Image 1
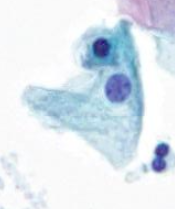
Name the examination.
Pap test, light microscopy.
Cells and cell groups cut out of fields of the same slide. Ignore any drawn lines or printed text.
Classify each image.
ASC-US.
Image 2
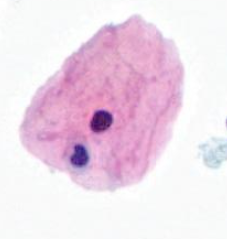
The finding here is superficial squamous cell(s).
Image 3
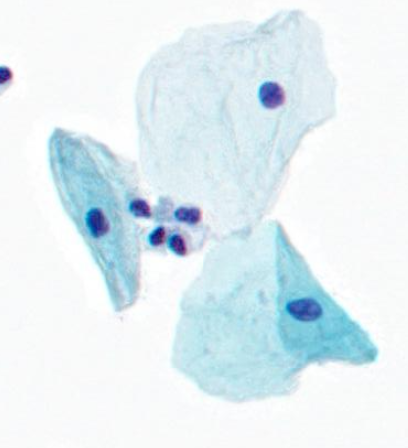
Seen here: intermediate squamous cell(s) (category: normal cellular component).
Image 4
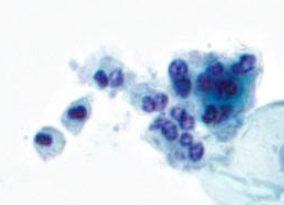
This shows neutrophil(s).
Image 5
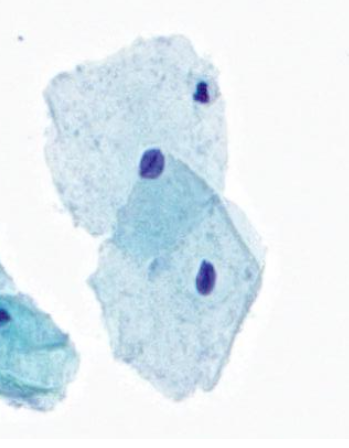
Intermediate squamous cell(s).
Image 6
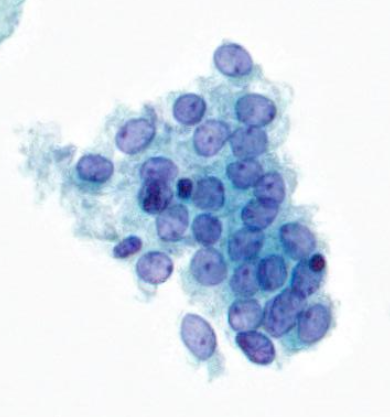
Interpretation: endocervical glandular cell(s).
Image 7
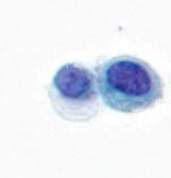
Seen here: HSIL (category: epithelial cell abnormality, squamous).
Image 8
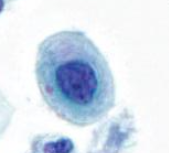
This shows ASC-H.